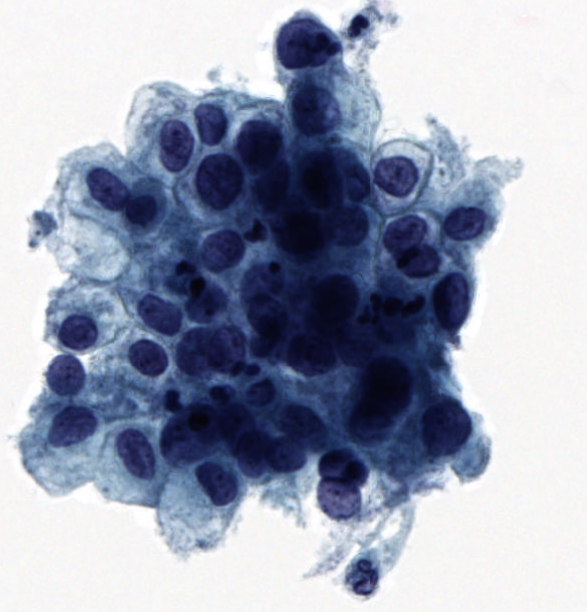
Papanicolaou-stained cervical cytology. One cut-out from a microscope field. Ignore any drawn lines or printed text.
{"finding": "LSIL", "category": "epithelial cell abnormality, squamous"}